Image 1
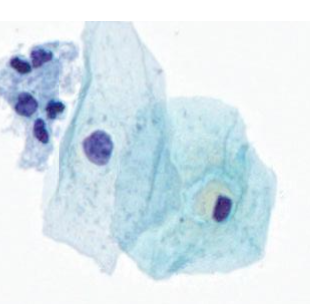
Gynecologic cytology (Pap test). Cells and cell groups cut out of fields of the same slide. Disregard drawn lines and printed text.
Finding: intermediate squamous cell(s)
Category: normal cellular component
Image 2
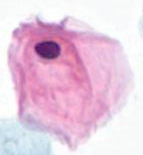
Finding: superficial squamous cell(s)
Category: normal cellular component
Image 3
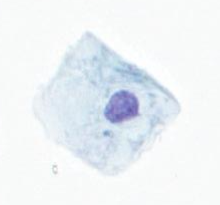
Finding: intermediate squamous cell(s)
Category: normal cellular component
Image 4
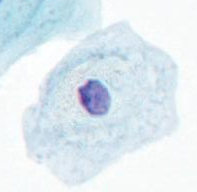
Finding: intermediate squamous cell(s)
Category: normal cellular component
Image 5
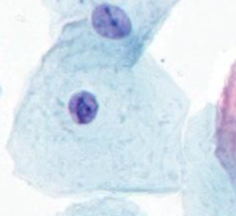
Finding: intermediate squamous cell(s)
Category: normal cellular component